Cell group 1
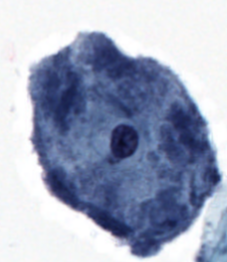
Papanicolaou-stained cervical cytology.
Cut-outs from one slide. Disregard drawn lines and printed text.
Finding: shift in flora suggestive of bacterial vaginosis
Category: organism
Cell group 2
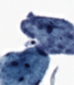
Finding: shift in flora suggestive of bacterial vaginosis
Category: organism